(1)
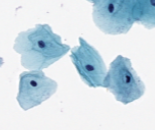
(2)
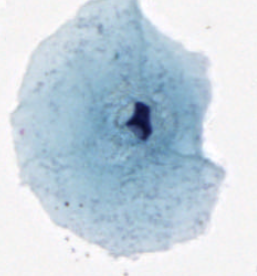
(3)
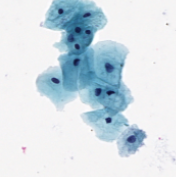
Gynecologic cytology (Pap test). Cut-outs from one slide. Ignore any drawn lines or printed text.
{"image_1": "intermediate squamous cell(s)", "image_2": "intermediate squamous cell(s)", "image_3": "intermediate squamous cell(s)"}